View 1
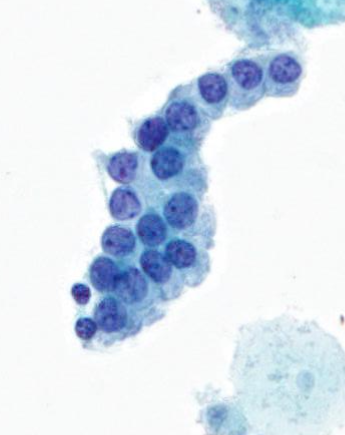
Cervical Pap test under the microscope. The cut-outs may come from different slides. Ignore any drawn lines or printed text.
Endocervical cell(s). Category: normal cellular component.
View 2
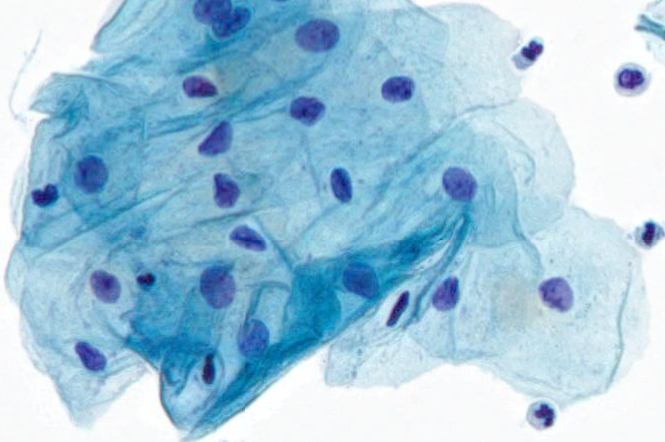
This shows intermediate squamous cell(s).
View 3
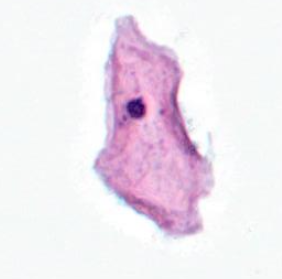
Seen here: superficial squamous cell(s) (category: normal cellular component).